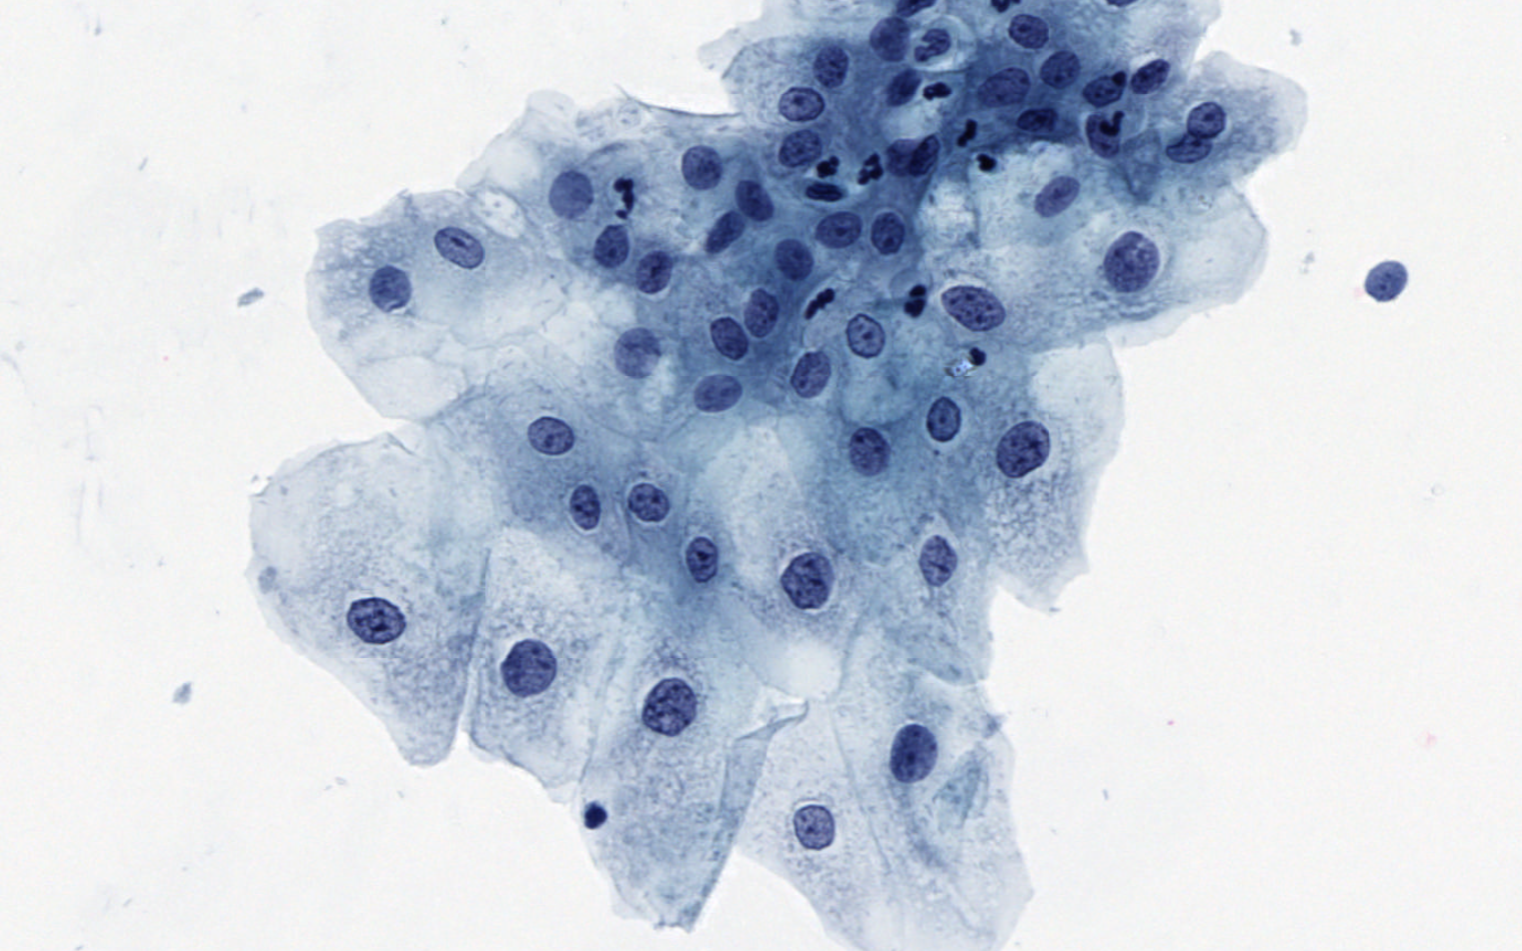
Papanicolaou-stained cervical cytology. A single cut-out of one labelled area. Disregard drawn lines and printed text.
Finding: intermediate squamous cell(s)
Category: normal cellular component